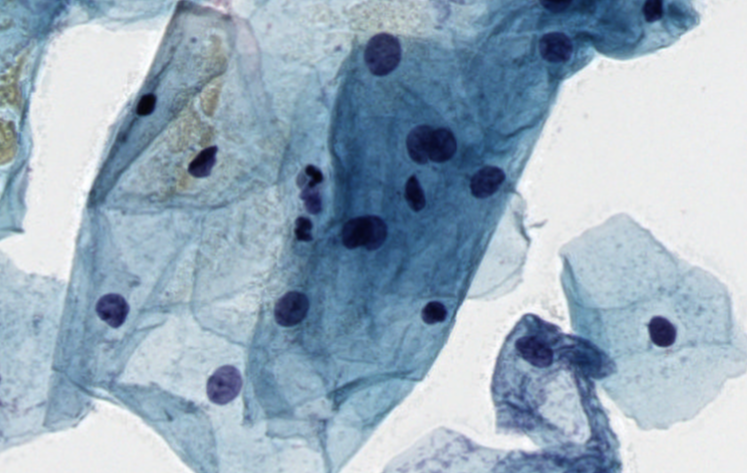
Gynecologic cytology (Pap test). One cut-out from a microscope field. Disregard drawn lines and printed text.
This shows intermediate squamous cell(s).